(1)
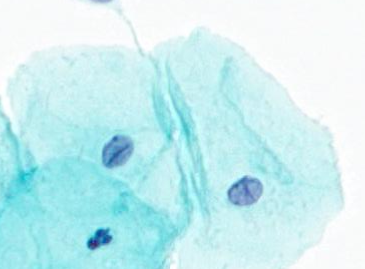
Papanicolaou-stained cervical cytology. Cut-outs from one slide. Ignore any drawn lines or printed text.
Finding: intermediate squamous cell(s)
Category: normal cellular component
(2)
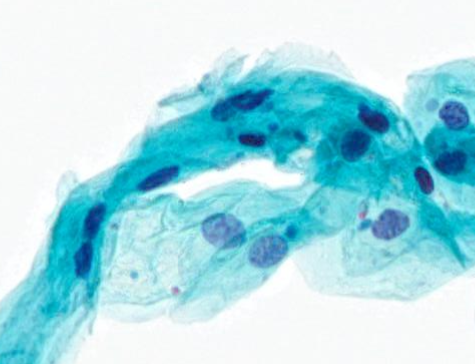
Finding: intermediate squamous cell(s)
Category: normal cellular component
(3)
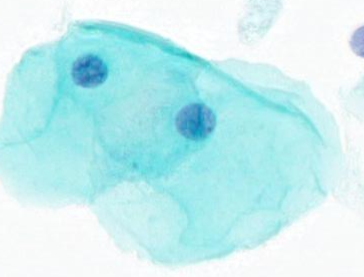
Finding: intermediate squamous cell(s)
Category: normal cellular component
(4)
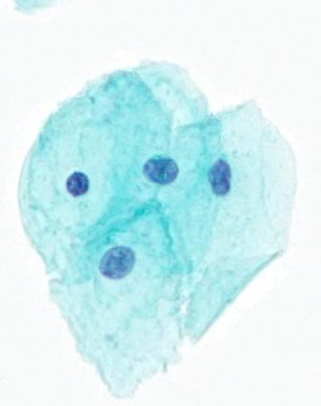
Finding: intermediate squamous cell(s)
Category: normal cellular component
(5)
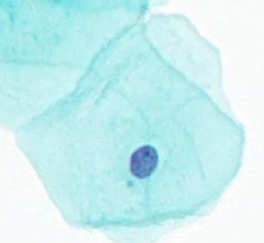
Finding: intermediate squamous cell(s)
Category: normal cellular component